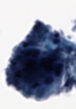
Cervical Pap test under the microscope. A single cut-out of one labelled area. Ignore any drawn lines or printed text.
{"finding": "endocervical cell(s)", "category": "normal cellular component"}